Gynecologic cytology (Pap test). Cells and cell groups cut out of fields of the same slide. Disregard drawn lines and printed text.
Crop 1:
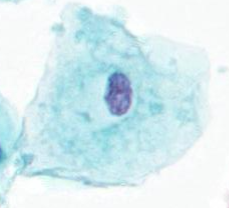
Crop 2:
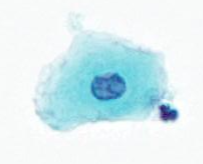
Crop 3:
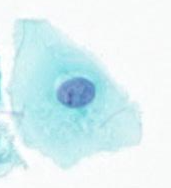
{"crop_1": "intermediate squamous cell(s)", "crop_2": "intermediate squamous cell(s)", "crop_3": "intermediate squamous cell(s)"}